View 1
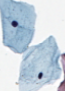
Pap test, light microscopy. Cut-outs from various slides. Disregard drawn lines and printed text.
Superficial squamous cell(s).
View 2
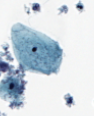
Seen here: intermediate squamous cell(s) (category: normal cellular component).
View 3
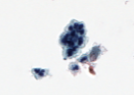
Polymorphonuclear neutrophil(s).